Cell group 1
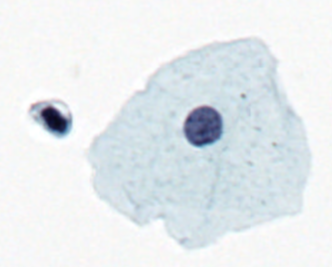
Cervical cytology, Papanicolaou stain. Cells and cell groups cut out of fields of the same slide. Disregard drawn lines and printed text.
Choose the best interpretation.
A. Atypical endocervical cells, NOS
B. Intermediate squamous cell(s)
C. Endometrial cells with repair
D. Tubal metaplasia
B. Intermediate squamous cell(s)
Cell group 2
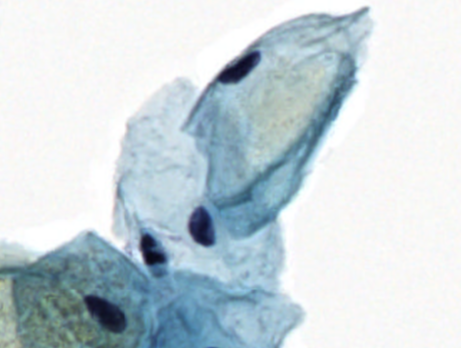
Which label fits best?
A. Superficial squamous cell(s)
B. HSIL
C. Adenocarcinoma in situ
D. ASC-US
A. Superficial squamous cell(s)